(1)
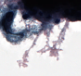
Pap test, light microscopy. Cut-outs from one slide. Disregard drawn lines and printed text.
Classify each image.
Candida spp.
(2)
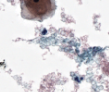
Seen here: Candida spp. (category: organism).
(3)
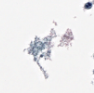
Seen here: Candida spp. (category: organism).
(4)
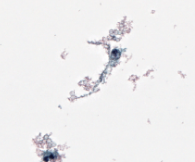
Candida spp. Category: organism.
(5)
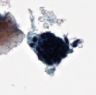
This shows atypical glandular cells, not otherwise specified (AGC-NOS).